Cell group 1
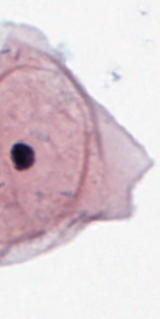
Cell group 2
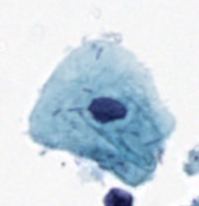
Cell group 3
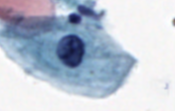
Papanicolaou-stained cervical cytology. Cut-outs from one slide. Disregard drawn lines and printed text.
Cell group 1: superficial squamous cell(s)
Cell group 2: intermediate squamous cell(s)
Cell group 3: parabasal cell(s)